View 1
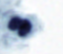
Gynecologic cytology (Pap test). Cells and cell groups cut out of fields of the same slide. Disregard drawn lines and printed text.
The finding here is polymorphonuclear neutrophil(s).
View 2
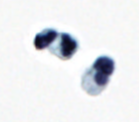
Read as polymorphonuclear neutrophil(s).
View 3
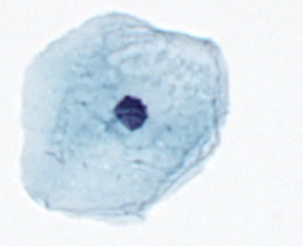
Read as intermediate squamous cell(s).
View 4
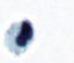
Read as polymorphonuclear neutrophil(s).
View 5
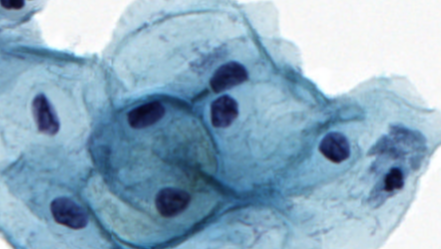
Intermediate squamous cell(s). Category: normal cellular component.
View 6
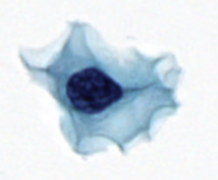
Seen here: ASC-US (category: epithelial cell abnormality, squamous).
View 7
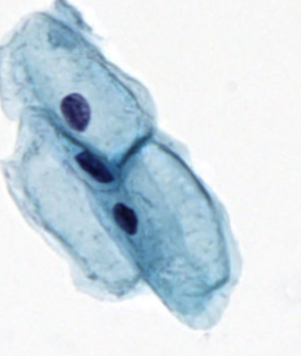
This shows intermediate squamous cell(s).
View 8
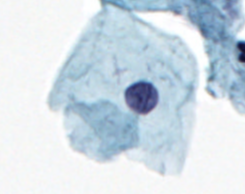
Seen here: intermediate squamous cell(s) (category: normal cellular component).